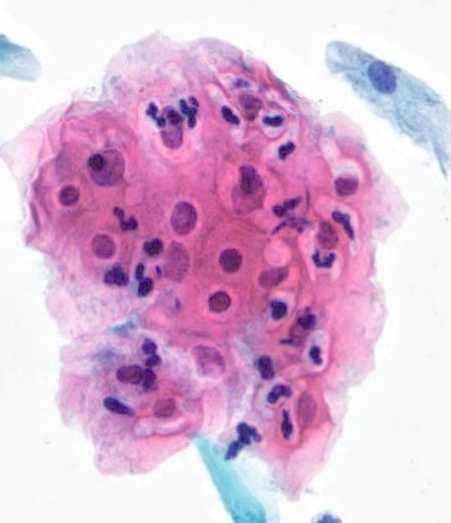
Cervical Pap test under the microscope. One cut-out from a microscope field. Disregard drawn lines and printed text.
{"finding": "ASC-US", "category": "epithelial cell abnormality, squamous"}